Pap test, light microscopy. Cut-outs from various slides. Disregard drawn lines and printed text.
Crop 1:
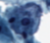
This shows Gardnerella vaginalis (shift in flora suggestive of bacterial vaginosis).
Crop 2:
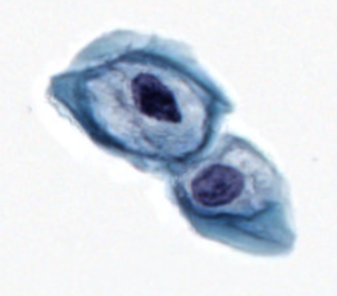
Read as low-grade squamous intraepithelial lesion (LSIL).
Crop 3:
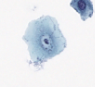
Squamous cell(s) with a perinuclear halo.
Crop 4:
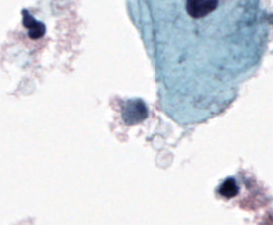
Seen here: Trichomonas vaginalis (category: organism).
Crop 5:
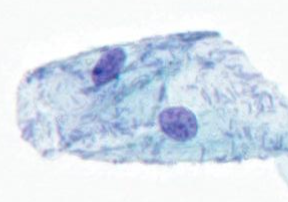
Intermediate squamous cell(s). Category: normal cellular component.